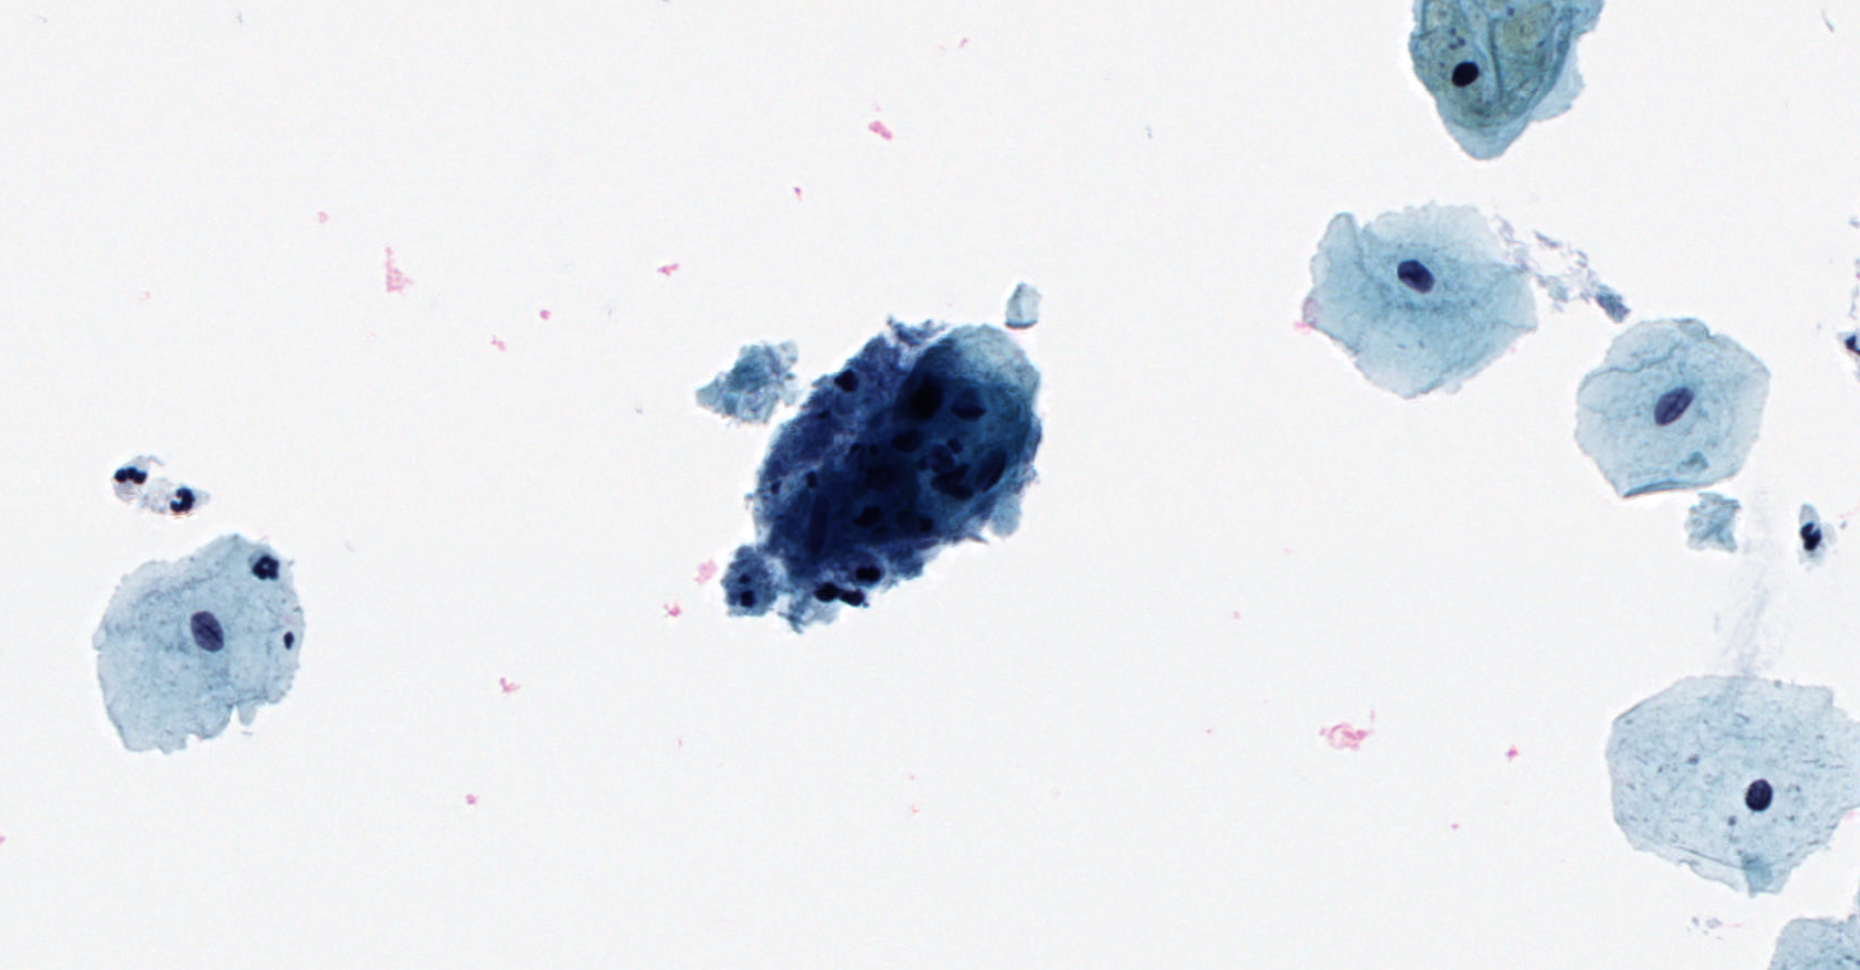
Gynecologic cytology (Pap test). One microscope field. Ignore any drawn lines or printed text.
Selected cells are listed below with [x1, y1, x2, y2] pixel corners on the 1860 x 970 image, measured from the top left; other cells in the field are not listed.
Intermediate squamous cell(s) at [76, 475, 393, 772]
ASC-H at [684, 281, 1123, 659]
Intermediate squamous cell(s) at [1239, 195, 1567, 412]
Superficial squamous cell(s) at [1514, 637, 1860, 970]
Intermediate squamous cell(s) at [1569, 292, 1777, 525]